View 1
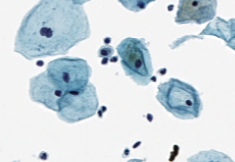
Gynecologic cytology (Pap test).
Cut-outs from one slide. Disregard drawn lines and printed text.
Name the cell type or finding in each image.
Read as intermediate squamous cell(s).
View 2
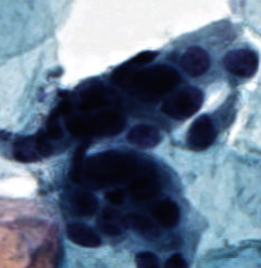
Interpretation: endocervical cell(s).
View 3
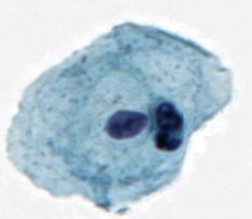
Read as intermediate squamous cell(s).
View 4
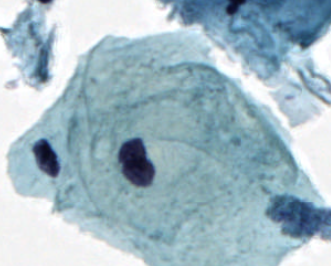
Intermediate squamous cell(s). Category: normal cellular component.